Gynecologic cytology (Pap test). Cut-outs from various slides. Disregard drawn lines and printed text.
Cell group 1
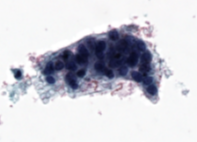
Squamous cell carcinoma (SCC).
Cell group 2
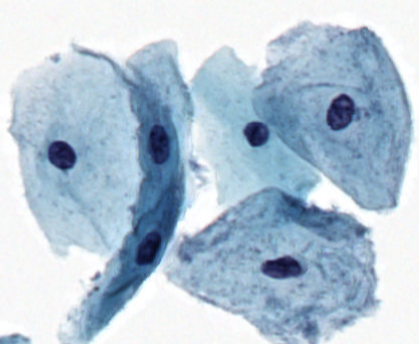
Intermediate squamous cell(s).
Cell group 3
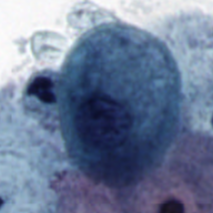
Seen here: squamous metaplasia (category: non-neoplastic finding).
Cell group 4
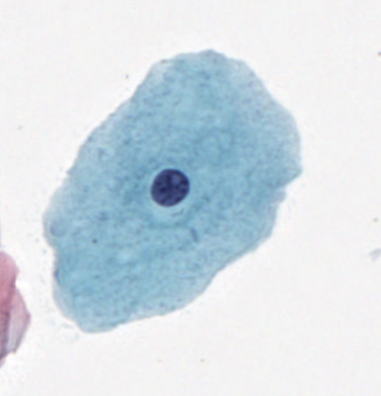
This shows intermediate squamous cell(s).
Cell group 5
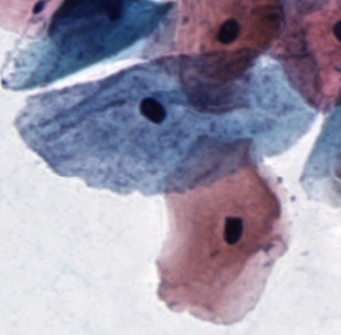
Interpretation: superficial squamous cell(s).
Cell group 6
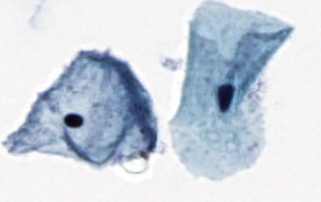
Seen here: intermediate squamous cell(s) (category: normal cellular component).
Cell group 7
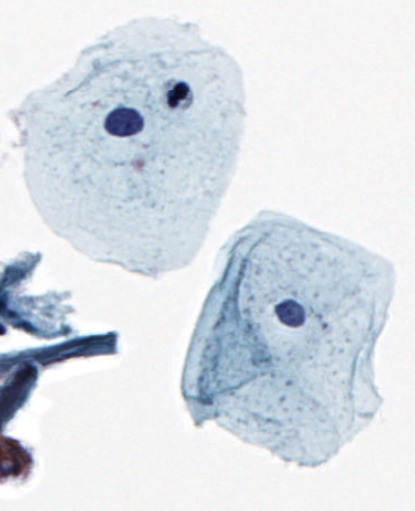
Intermediate squamous cell(s). Category: normal cellular component.
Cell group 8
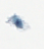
Interpretation: Trichomonas vaginalis.